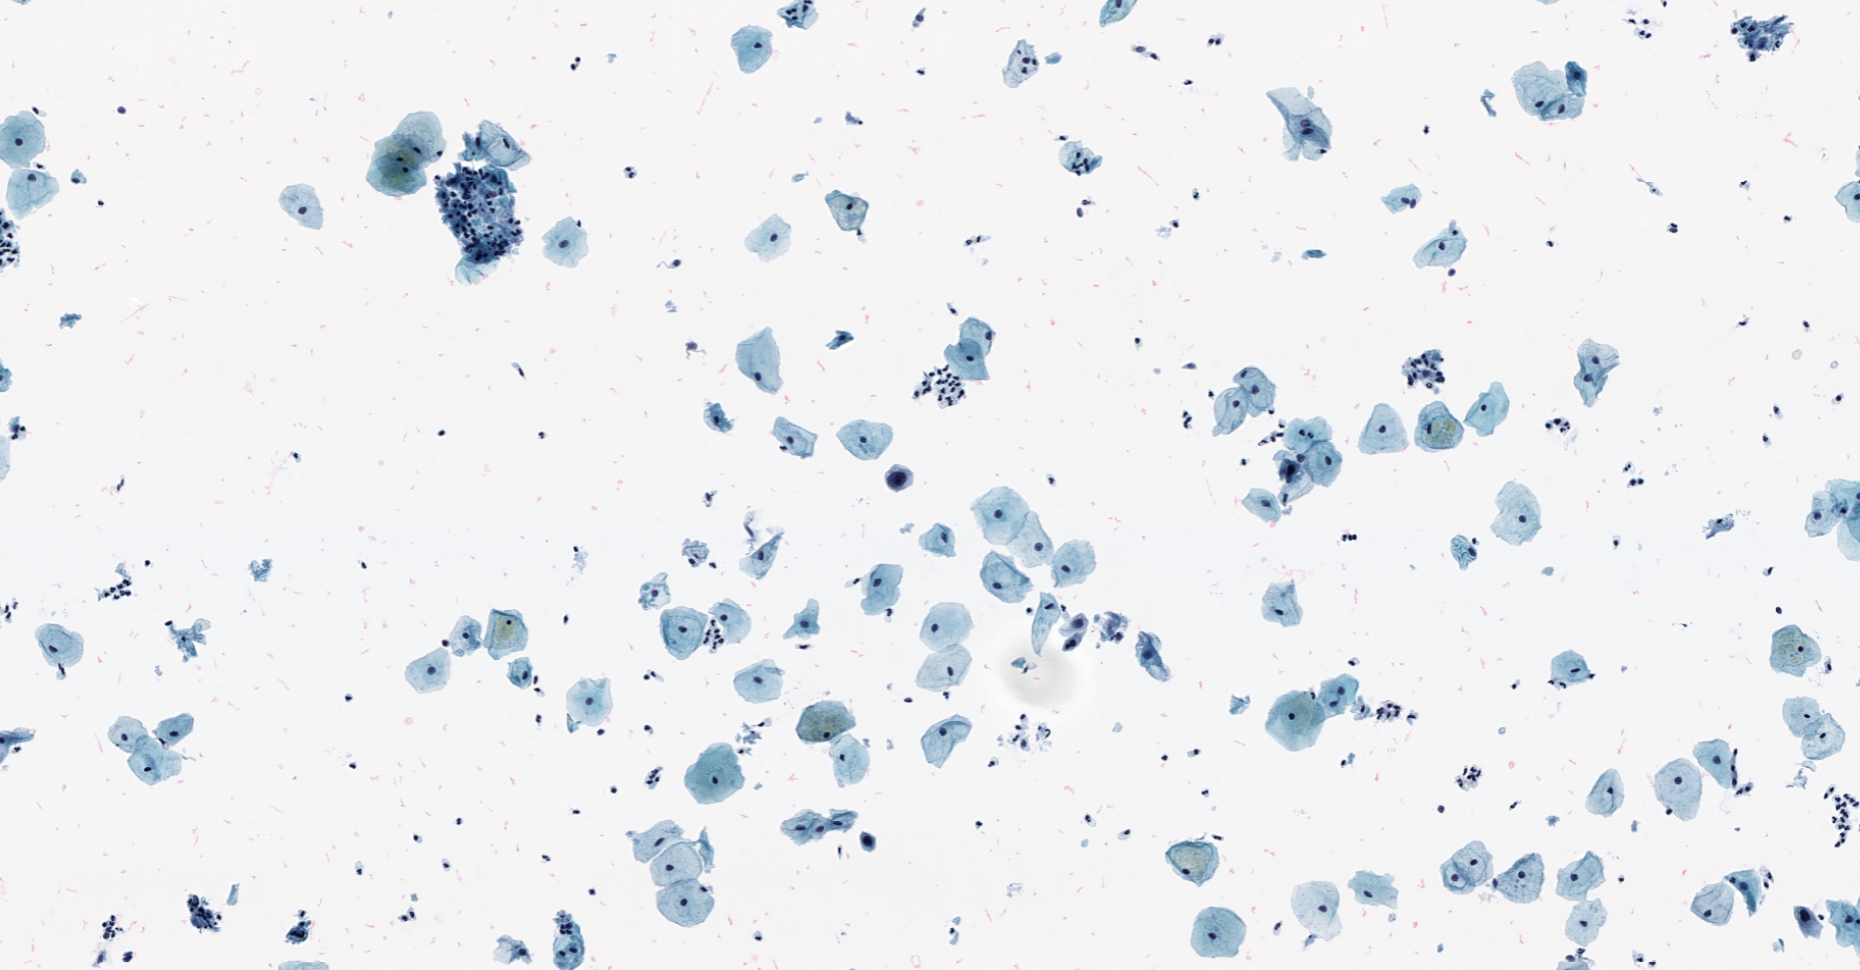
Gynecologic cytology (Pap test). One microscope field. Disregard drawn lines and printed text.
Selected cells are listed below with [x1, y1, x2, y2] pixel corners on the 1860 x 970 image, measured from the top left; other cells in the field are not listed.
1. HSIL: [852, 425, 937, 515]